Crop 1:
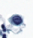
Pap test, light microscopy.
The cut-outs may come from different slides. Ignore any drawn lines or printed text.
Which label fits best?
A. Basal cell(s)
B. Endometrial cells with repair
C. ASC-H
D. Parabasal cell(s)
C. ASC-H
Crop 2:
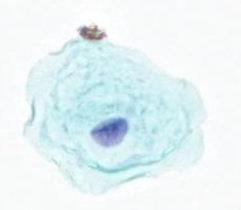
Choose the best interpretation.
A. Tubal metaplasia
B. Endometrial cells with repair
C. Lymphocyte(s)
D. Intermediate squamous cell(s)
D. Intermediate squamous cell(s)
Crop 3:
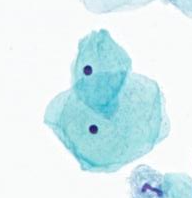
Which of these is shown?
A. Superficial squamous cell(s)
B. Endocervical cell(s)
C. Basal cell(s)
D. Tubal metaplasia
A. Superficial squamous cell(s)